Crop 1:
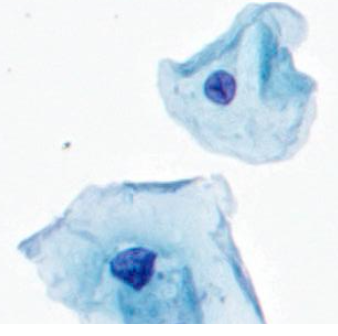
Cervical cytology, Papanicolaou stain.
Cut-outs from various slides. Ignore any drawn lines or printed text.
{"finding": "intermediate squamous cell(s)", "category": "normal cellular component"}
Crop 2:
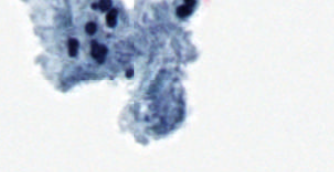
{"finding": "neutrophil(s)"}
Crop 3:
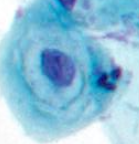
{"finding": "squamous metaplasia", "category": "non-neoplastic finding"}